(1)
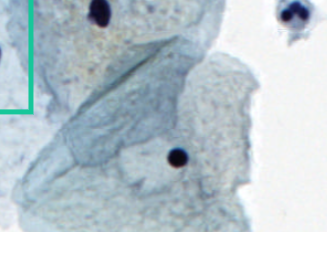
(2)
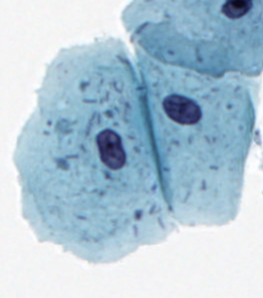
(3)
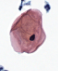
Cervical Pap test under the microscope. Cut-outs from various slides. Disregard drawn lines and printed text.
Image 1: superficial squamous cell(s)
Image 2: intermediate squamous cell(s)
Image 3: superficial squamous cell(s)